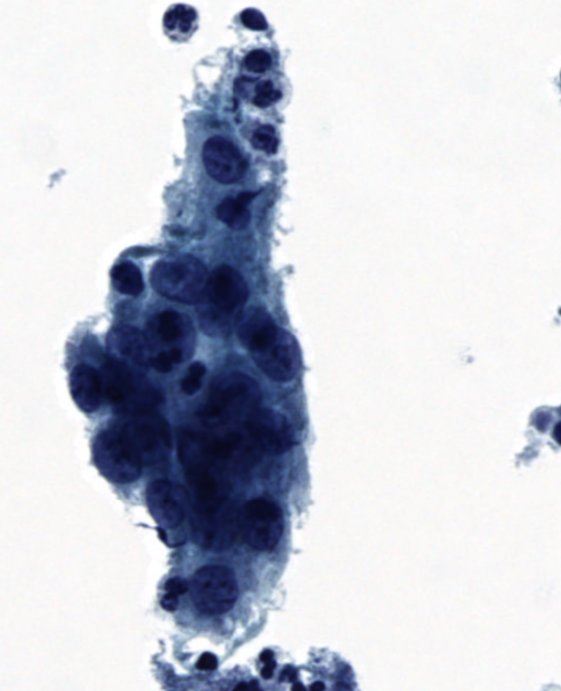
Gynecologic cytology (Pap test).
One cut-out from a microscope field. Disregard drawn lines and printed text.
The finding here is high-grade squamous intraepithelial lesion (HSIL).